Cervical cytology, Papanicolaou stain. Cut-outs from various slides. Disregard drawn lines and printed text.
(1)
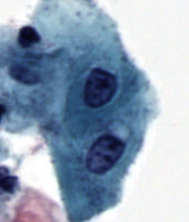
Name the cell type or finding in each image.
Intermediate squamous cell(s).
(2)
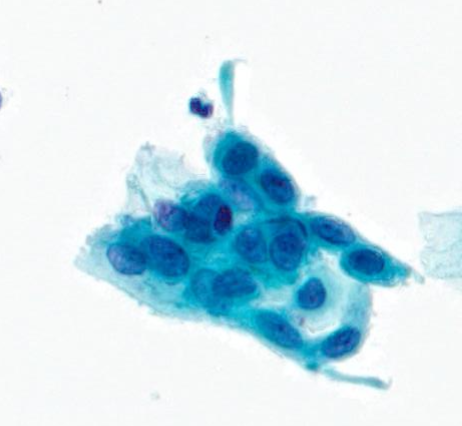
Squamous metaplasia.
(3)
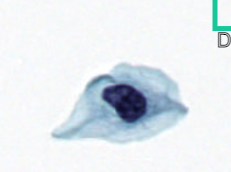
Read as LSIL.
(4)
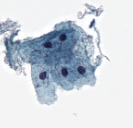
This shows Gardnerella vaginalis (shift in flora suggestive of bacterial vaginosis).